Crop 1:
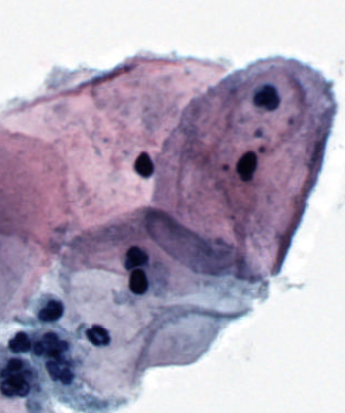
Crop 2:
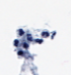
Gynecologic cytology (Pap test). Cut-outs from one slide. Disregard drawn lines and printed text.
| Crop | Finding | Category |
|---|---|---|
| 1 | superficial squamous cell(s) | normal cellular component |
| 2 | neutrophil(s) | - |